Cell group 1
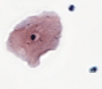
Pap test, light microscopy.
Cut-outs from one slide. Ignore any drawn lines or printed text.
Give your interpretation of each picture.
This shows superficial squamous cell(s).
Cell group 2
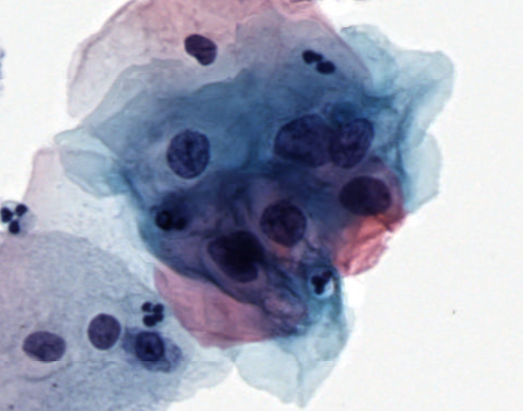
The finding here is low-grade squamous intraepithelial lesion (LSIL).
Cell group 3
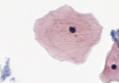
Read as superficial squamous cell(s).
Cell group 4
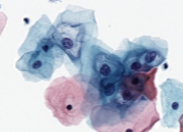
Read as low-grade squamous intraepithelial lesion (LSIL).
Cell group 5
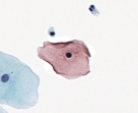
The finding here is superficial squamous cell(s).